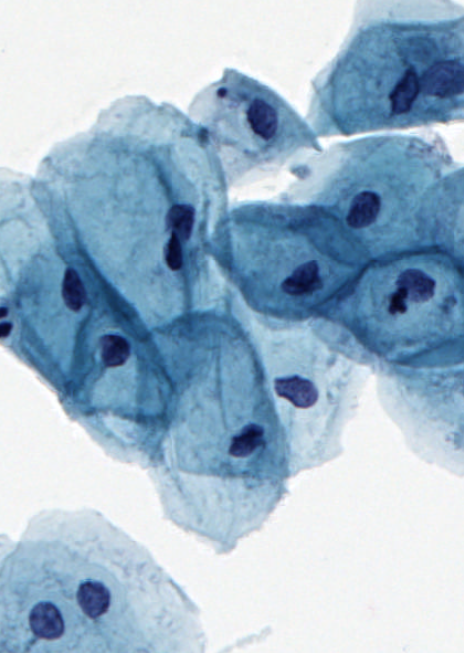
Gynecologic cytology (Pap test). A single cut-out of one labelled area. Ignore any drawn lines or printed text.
{"finding": "ASC-US", "category": "epithelial cell abnormality, squamous"}